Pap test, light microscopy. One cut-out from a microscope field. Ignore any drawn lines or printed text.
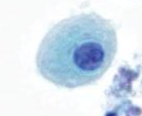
Interpretation: parabasal cell(s).